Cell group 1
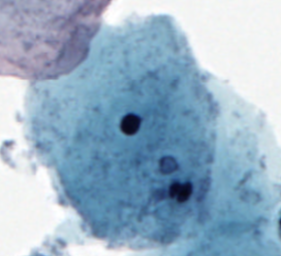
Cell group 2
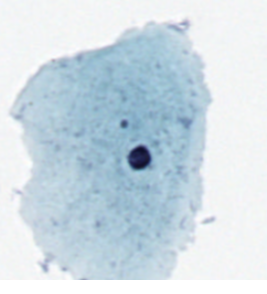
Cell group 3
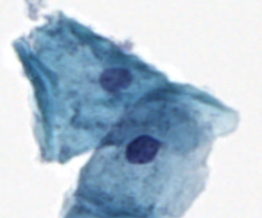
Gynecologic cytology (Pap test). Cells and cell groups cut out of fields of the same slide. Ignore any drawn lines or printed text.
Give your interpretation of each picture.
Cell group 1: superficial squamous cell(s)
Cell group 2: superficial squamous cell(s)
Cell group 3: intermediate squamous cell(s)